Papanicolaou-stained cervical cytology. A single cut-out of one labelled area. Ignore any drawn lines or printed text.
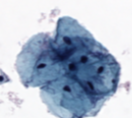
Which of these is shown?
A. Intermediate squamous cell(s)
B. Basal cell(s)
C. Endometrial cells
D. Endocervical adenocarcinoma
A. Intermediate squamous cell(s)